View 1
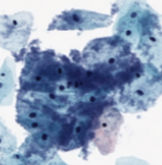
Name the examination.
Cervical Pap test under the microscope.
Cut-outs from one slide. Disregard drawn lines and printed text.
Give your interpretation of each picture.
The finding here is Gardnerella vaginalis.
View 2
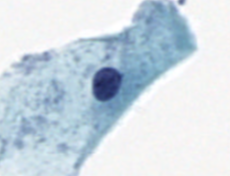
Interpretation: intermediate squamous cell(s).
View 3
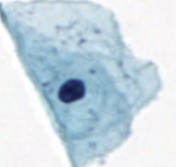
The finding here is superficial squamous cell(s).
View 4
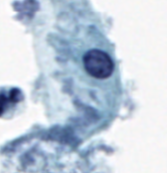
Intermediate squamous cell(s).
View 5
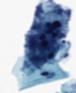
Gardnerella vaginalis.